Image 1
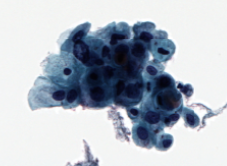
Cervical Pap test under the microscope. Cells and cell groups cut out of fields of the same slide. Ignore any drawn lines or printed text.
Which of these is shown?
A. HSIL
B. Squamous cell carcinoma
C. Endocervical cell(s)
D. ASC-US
A. HSIL
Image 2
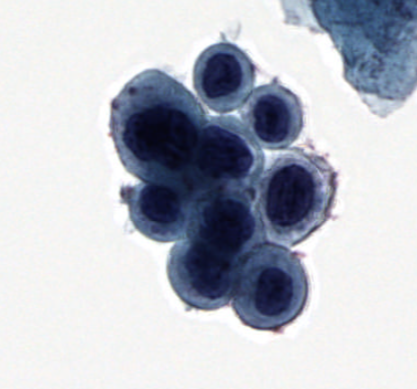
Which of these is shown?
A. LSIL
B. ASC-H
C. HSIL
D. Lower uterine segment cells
C. HSIL